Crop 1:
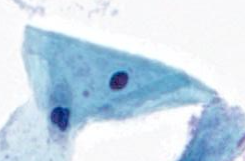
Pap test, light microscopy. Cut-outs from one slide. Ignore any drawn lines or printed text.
Superficial squamous cell(s).
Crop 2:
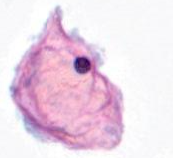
Superficial squamous cell(s).
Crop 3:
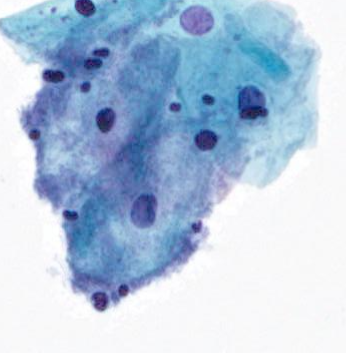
This shows Gardnerella vaginalis (shift in flora suggestive of bacterial vaginosis).
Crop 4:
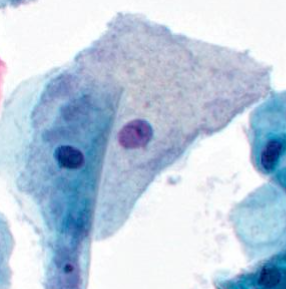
Gardnerella vaginalis (shift in flora suggestive of bacterial vaginosis).
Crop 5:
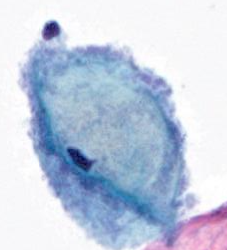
Gardnerella vaginalis (shift in flora suggestive of bacterial vaginosis).
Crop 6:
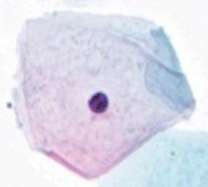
Superficial squamous cell(s).
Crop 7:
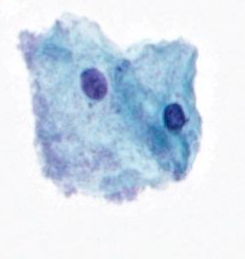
Interpretation: Gardnerella vaginalis (shift in flora suggestive of bacterial vaginosis).
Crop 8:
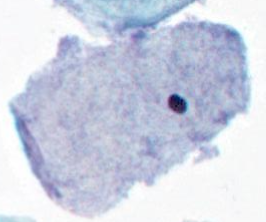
The finding here is Gardnerella vaginalis (shift in flora suggestive of bacterial vaginosis).